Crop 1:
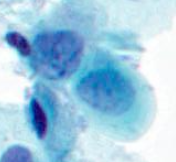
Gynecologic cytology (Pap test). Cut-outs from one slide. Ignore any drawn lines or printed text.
Finding: atypical squamous cells, cannot exclude HSIL (ASC-H)
Category: epithelial cell abnormality, squamous
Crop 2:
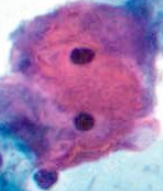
Finding: superficial squamous cell(s)
Category: normal cellular component
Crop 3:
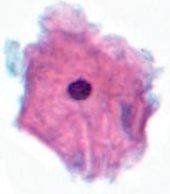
Finding: superficial squamous cell(s)
Category: normal cellular component
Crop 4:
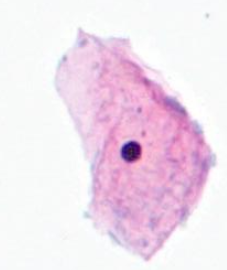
Finding: superficial squamous cell(s)
Category: normal cellular component
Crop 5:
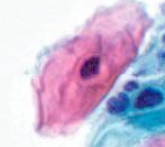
Finding: superficial squamous cell(s)
Category: normal cellular component